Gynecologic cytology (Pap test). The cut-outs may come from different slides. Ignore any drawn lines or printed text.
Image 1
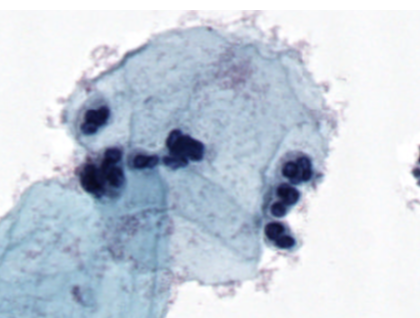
Seen here: intermediate squamous cell(s) (category: normal cellular component).
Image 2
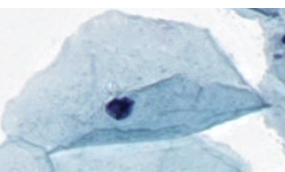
This shows intermediate squamous cell(s).
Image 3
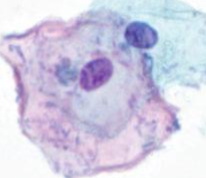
This shows superficial squamous cell(s).
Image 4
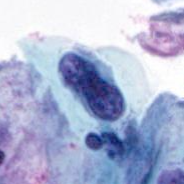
Interpretation: high-grade squamous intraepithelial lesion (HSIL).
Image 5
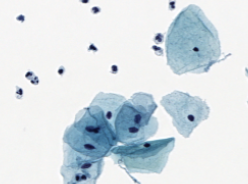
Intermediate squamous cell(s).